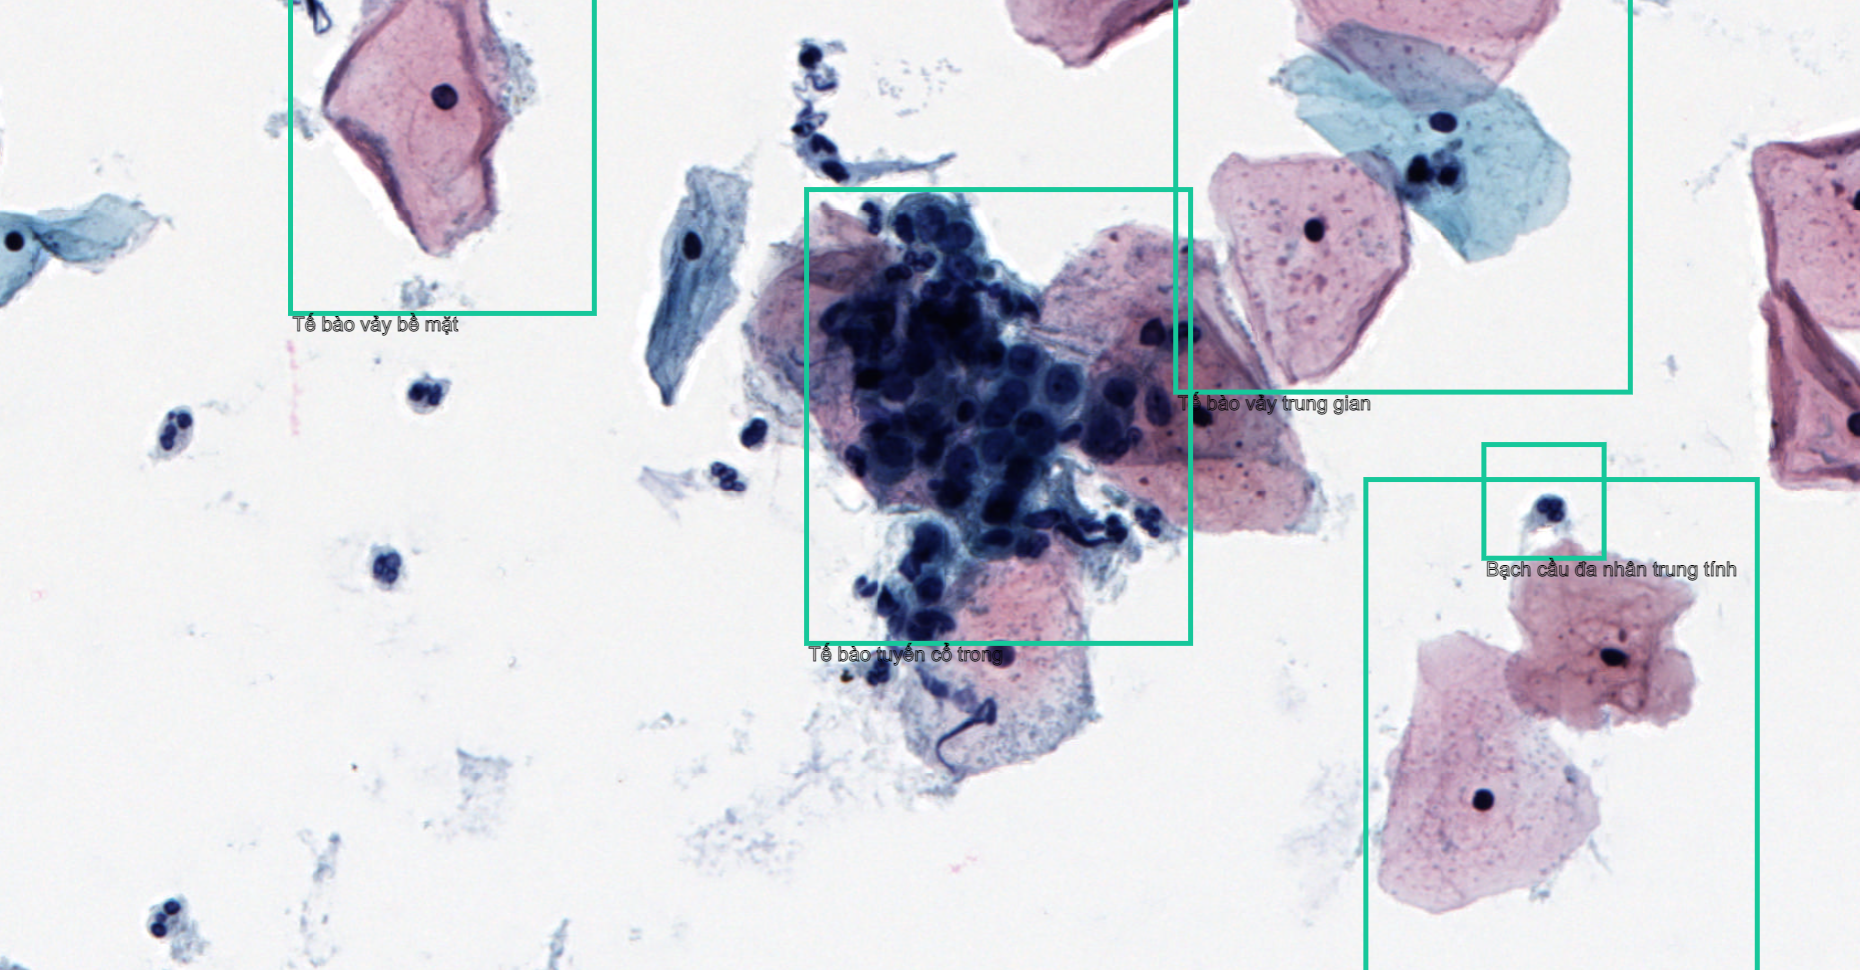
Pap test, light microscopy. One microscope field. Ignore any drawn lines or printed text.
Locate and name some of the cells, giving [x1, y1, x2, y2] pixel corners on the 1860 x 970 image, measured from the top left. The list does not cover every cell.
1. Neutrophil(s): [92, 364, 240, 504]
2. Superficial squamous cell(s): [291, 0, 594, 313]
3. Neutrophil(s): [387, 346, 500, 464]
4. Neutrophil(s): [649, 396, 782, 530]
5. Endocervical cell(s): [807, 190, 1191, 643]
6. Intermediate squamous cell(s): [1176, 0, 1630, 392]
7. Superficial squamous cell(s): [1366, 480, 1757, 970]
8. Neutrophil(s): [1484, 445, 1604, 558]